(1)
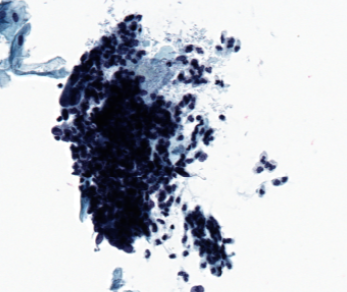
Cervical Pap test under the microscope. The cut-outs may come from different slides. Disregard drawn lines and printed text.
The finding here is polymorphonuclear neutrophil(s).
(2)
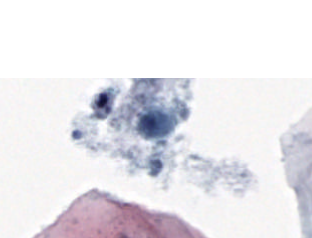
Seen here: Trichomonas vaginalis (category: organism).
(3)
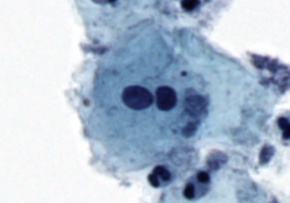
Intermediate squamous cell(s). Category: normal cellular component.
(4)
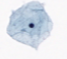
Read as superficial squamous cell(s).
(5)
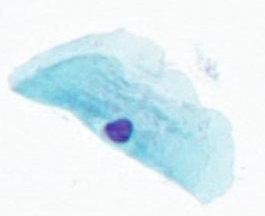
Intermediate squamous cell(s). Category: normal cellular component.
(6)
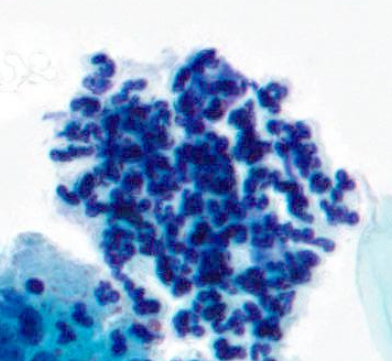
The finding here is polymorphonuclear neutrophil(s).